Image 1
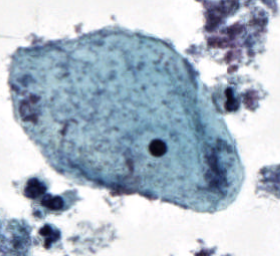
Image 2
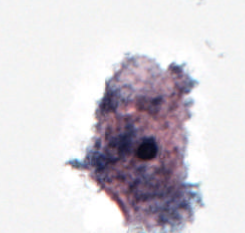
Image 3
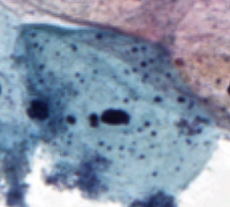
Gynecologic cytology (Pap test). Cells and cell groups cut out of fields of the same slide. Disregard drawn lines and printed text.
Image 1: superficial squamous cell(s)
Image 2: superficial squamous cell(s)
Image 3: superficial squamous cell(s)